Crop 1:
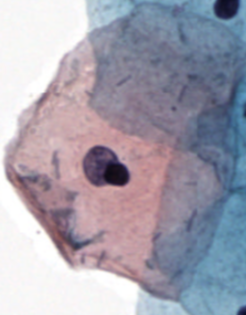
Papanicolaou-stained cervical cytology.
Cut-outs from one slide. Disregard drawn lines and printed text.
Interpretation: superficial squamous cell(s).
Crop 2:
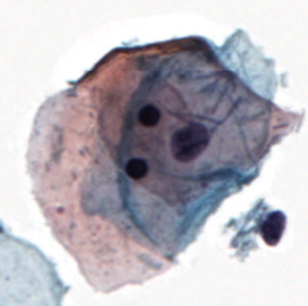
This shows superficial squamous cell(s).
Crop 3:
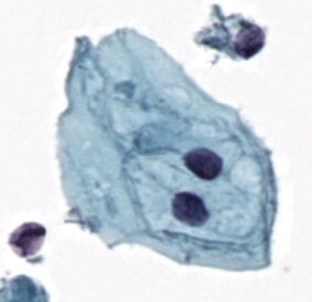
Intermediate squamous cell(s). Category: normal cellular component.